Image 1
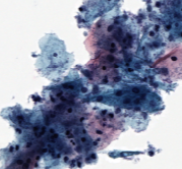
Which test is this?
Pap test, light microscopy.
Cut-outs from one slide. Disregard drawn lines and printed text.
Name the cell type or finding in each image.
This shows shift in flora suggestive of bacterial vaginosis.
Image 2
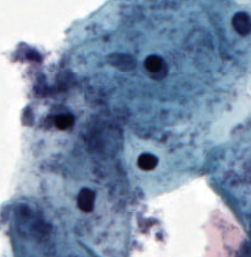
Interpretation: shift in flora suggestive of bacterial vaginosis.
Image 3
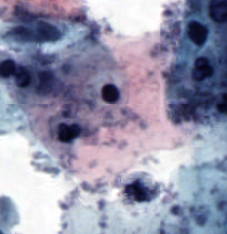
Seen here: shift in flora suggestive of bacterial vaginosis (category: organism).